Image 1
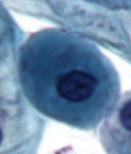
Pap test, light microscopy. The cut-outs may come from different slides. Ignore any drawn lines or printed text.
Squamous metaplasia. Category: non-neoplastic finding.
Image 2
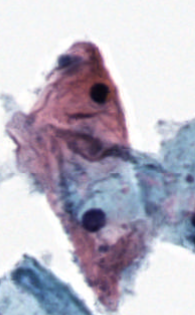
Superficial squamous cell(s).
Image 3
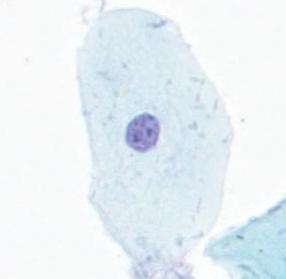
Interpretation: intermediate squamous cell(s).
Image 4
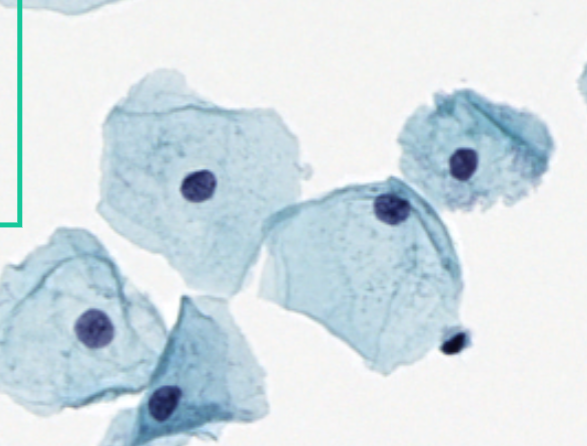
This shows intermediate squamous cell(s).
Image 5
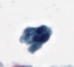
The finding here is endocervical cell(s).
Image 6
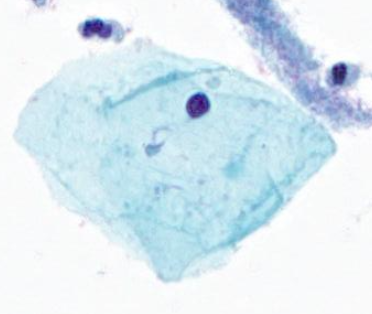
Seen here: superficial squamous cell(s) (category: normal cellular component).
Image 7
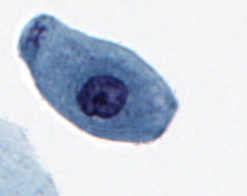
Seen here: parabasal cell(s) (category: normal cellular component).
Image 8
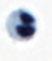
This shows polymorphonuclear neutrophil(s).